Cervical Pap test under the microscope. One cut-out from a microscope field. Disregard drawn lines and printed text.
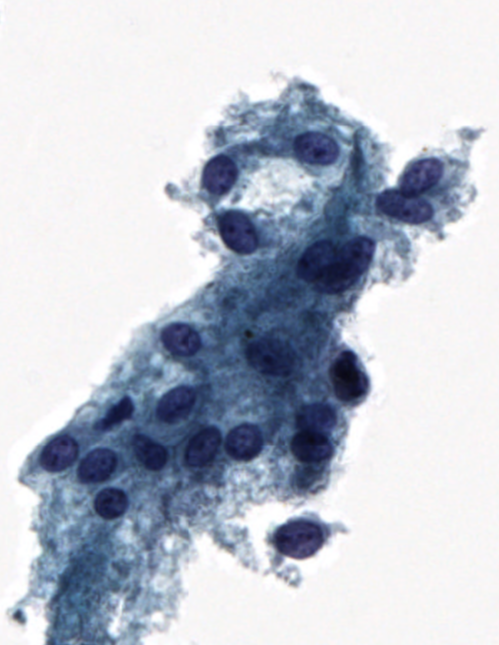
Finding: endocervical glandular cell(s)
Category: normal cellular component